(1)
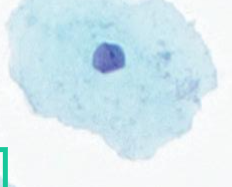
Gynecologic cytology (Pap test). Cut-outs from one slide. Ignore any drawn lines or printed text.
Read as intermediate squamous cell(s).
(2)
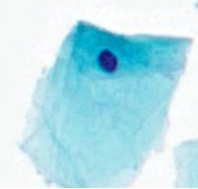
Superficial squamous cell(s).
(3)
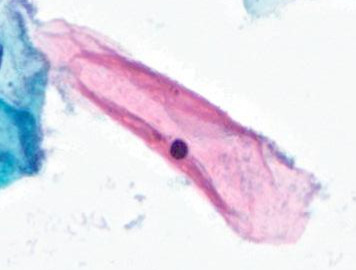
This shows superficial squamous cell(s).